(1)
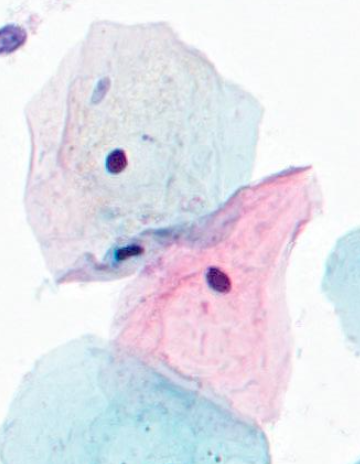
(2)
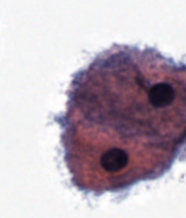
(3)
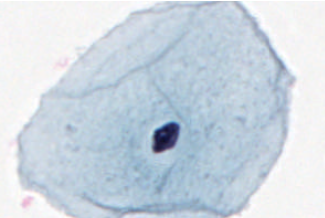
Papanicolaou-stained cervical cytology.
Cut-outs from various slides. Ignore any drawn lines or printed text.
Image 1: superficial squamous cell(s)
Image 2: superficial squamous cell(s)
Image 3: intermediate squamous cell(s)